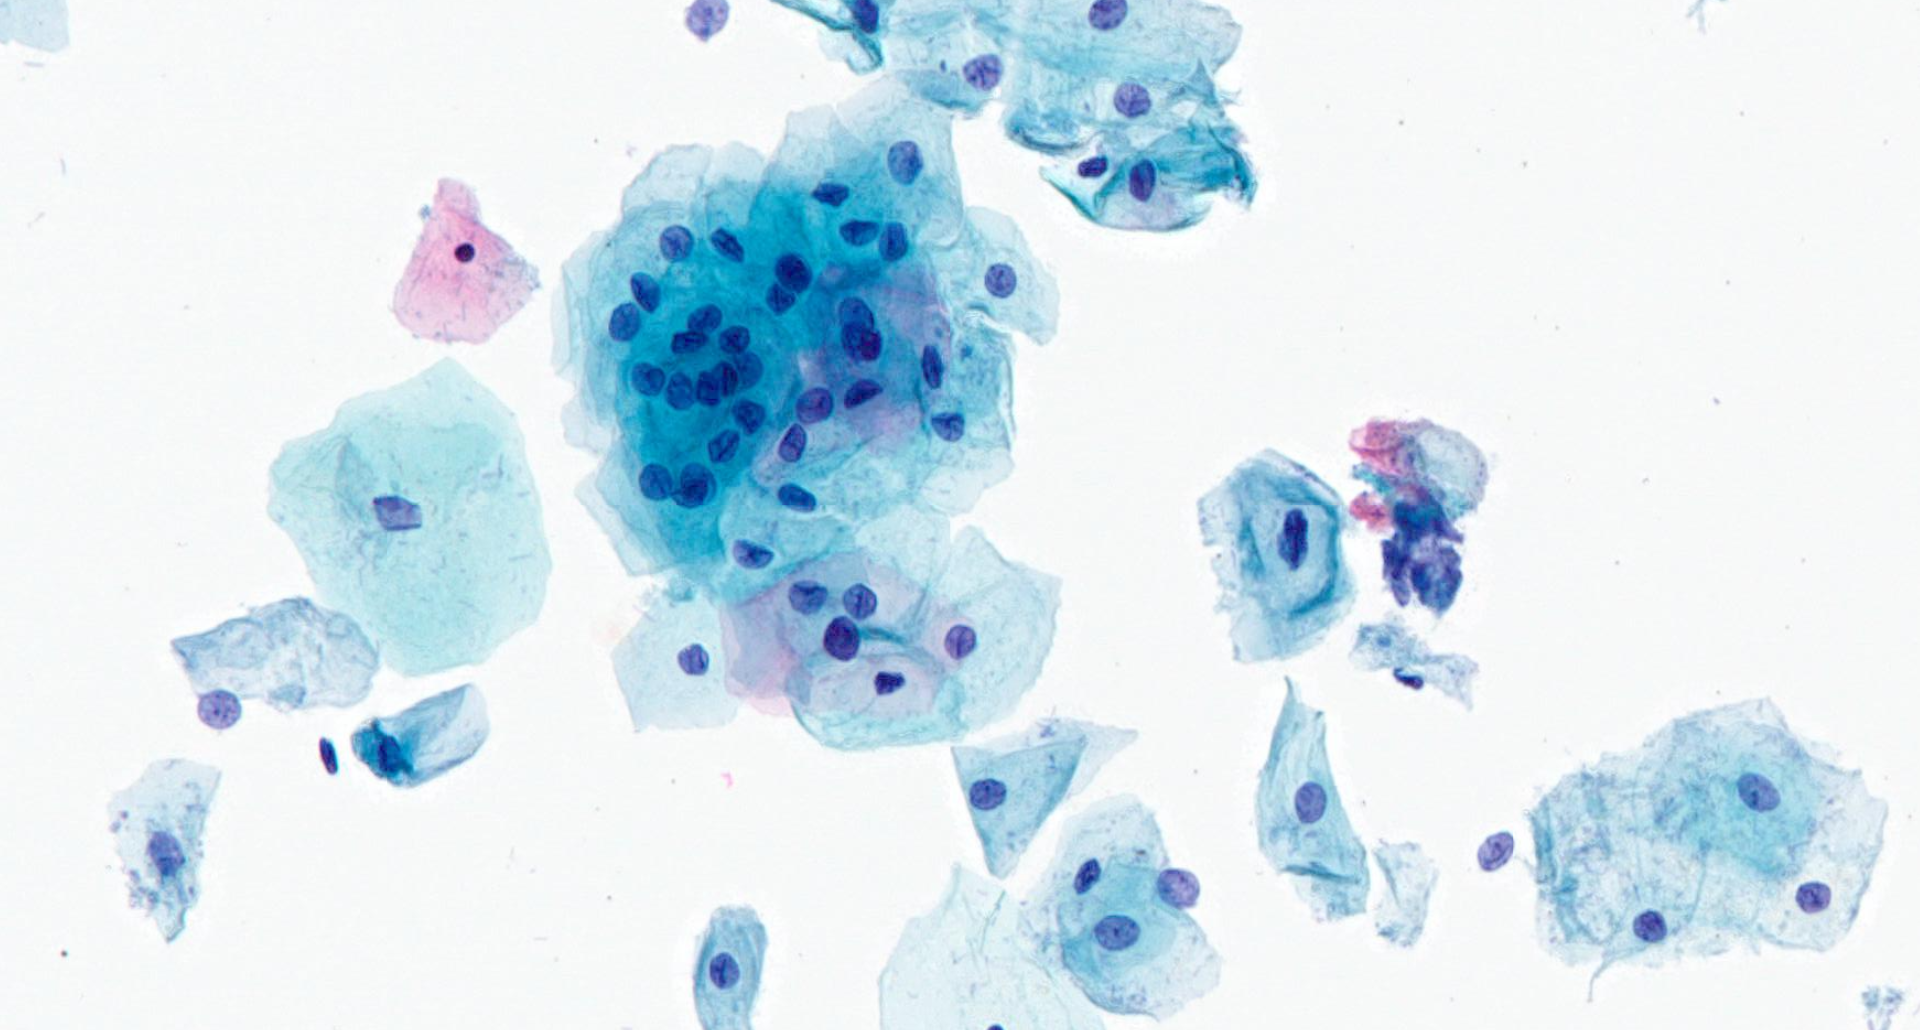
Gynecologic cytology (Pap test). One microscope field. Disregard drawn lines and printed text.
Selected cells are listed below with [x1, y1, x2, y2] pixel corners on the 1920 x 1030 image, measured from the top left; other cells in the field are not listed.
- [225, 356, 568, 703]: intermediate squamous cell(s)
- [334, 139, 566, 360]: superficial squamous cell(s)
- [503, 56, 1085, 760]: intermediate squamous cell(s)
- [932, 706, 1238, 1024]: intermediate squamous cell(s)
- [1487, 676, 1902, 1017]: intermediate squamous cell(s)